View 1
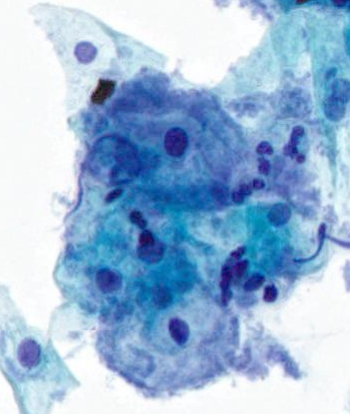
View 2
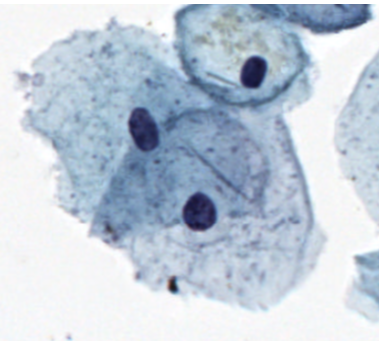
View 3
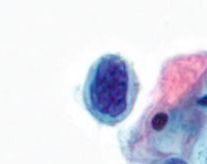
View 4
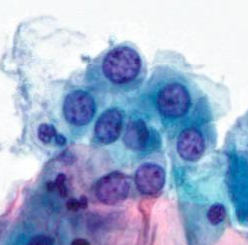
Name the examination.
Cervical cytology, Papanicolaou stain.
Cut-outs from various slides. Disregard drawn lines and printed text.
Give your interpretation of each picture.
View 1: Gardnerella vaginalis (shift in flora suggestive of bacterial vaginosis)
View 2: Gardnerella vaginalis (shift in flora suggestive of bacterial vaginosis)
View 3: high-grade squamous intraepithelial lesion (HSIL)
View 4: squamous metaplasia